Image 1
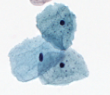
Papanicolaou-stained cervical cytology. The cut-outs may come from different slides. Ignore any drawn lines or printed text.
Finding: superficial squamous cell(s)
Category: normal cellular component
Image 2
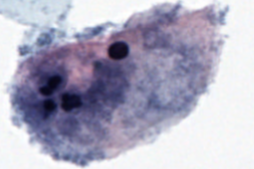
Finding: shift in flora suggestive of bacterial vaginosis
Category: organism
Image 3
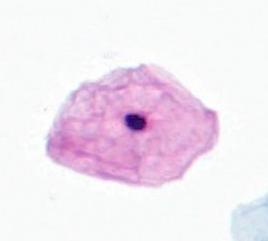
Finding: superficial squamous cell(s)
Category: normal cellular component
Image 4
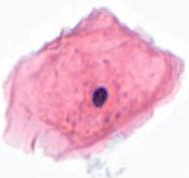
Finding: superficial squamous cell(s)
Category: normal cellular component